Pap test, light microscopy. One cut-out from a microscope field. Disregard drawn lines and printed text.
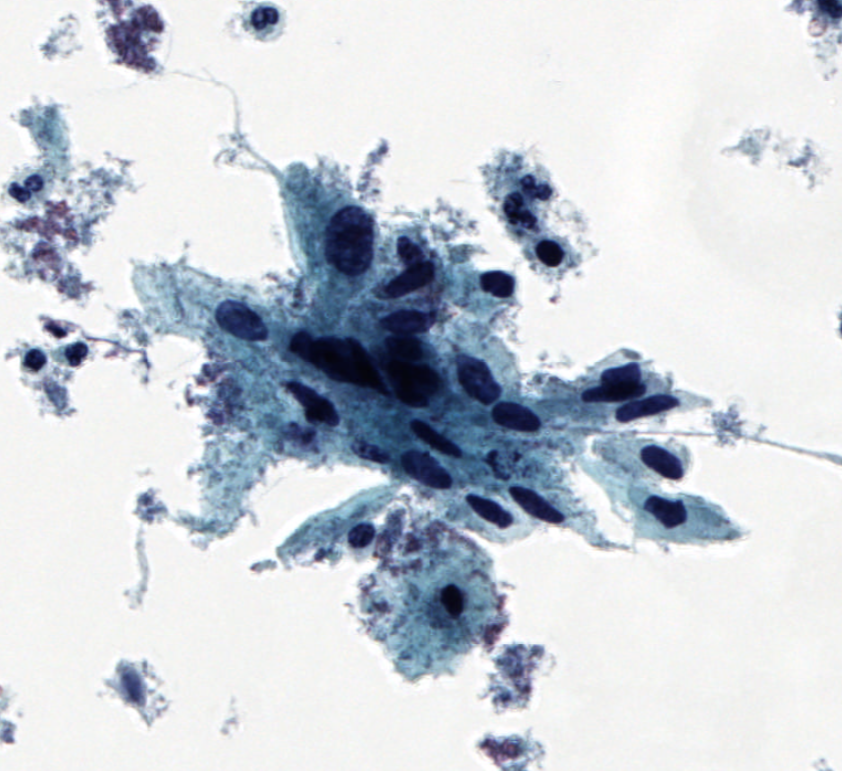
Interpretation: squamous cell carcinoma (SCC).